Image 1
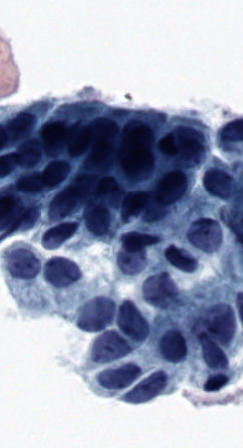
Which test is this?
Cervical cytology, Papanicolaou stain.
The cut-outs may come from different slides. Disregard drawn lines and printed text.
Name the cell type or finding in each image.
Endocervical cells with repair.
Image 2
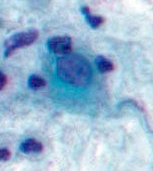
Seen here: squamous metaplasia (category: non-neoplastic finding).